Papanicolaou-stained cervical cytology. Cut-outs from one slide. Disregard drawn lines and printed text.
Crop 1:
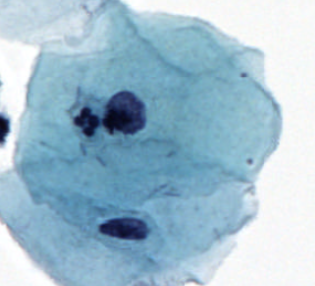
The finding here is intermediate squamous cell(s).
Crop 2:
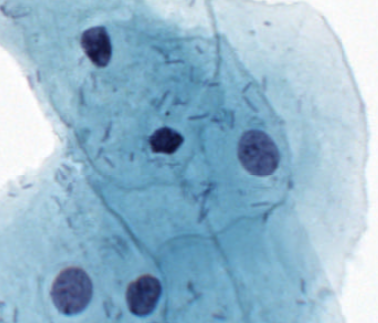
Interpretation: intermediate squamous cell(s).
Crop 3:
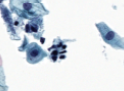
The finding here is polymorphonuclear neutrophil(s).
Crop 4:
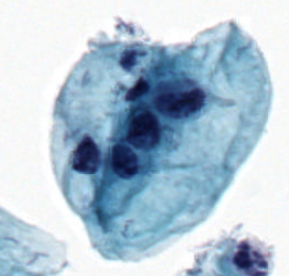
Interpretation: intermediate squamous cell(s).
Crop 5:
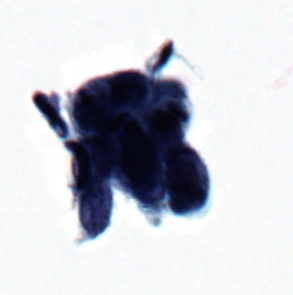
Adenocarcinoma, not otherwise specified. Category: epithelial cell abnormality, glandular.
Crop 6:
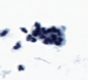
Read as polymorphonuclear neutrophil(s).